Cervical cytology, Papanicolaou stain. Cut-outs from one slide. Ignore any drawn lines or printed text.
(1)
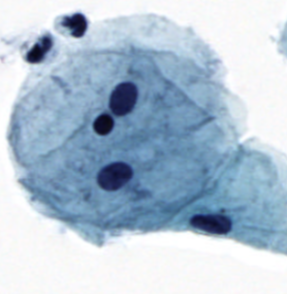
The finding here is superficial squamous cell(s).
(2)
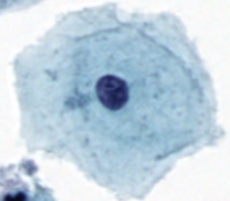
Intermediate squamous cell(s).
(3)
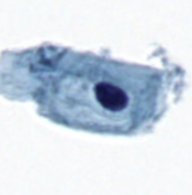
Intermediate squamous cell(s).
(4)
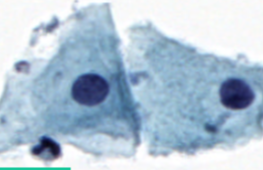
The finding here is intermediate squamous cell(s).
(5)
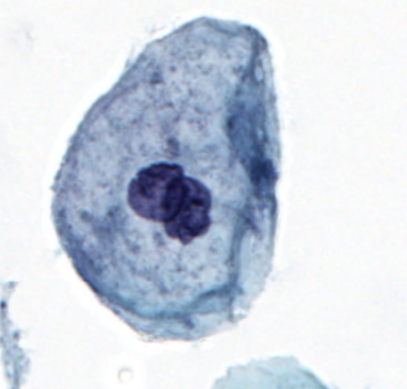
The finding here is LSIL.
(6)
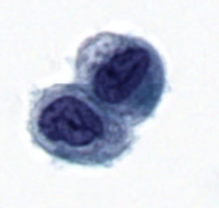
Interpretation: HSIL.
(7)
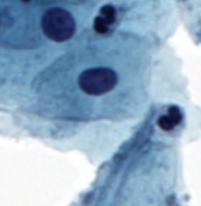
Intermediate squamous cell(s).
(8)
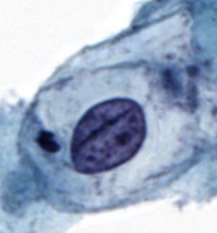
The finding here is LSIL.